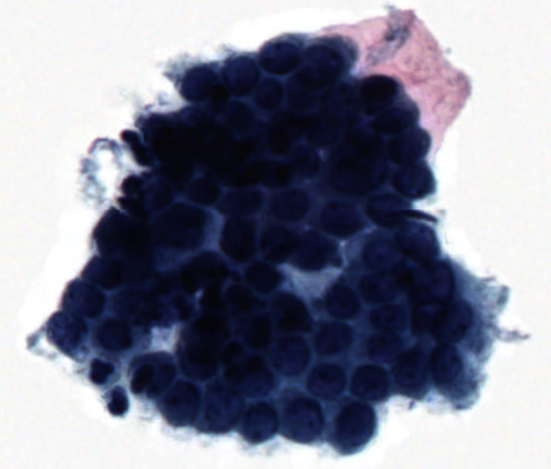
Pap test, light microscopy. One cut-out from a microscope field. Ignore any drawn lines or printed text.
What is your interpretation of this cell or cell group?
The finding here is endocervical cell(s).